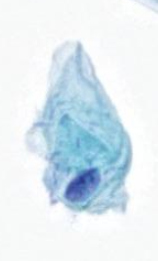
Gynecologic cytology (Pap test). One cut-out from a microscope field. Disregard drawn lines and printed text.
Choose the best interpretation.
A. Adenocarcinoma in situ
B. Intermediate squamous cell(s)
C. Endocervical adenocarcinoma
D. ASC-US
B. Intermediate squamous cell(s)